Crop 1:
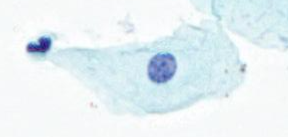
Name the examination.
Cervical cytology, Papanicolaou stain.
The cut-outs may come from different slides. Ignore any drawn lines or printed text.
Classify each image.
Interpretation: ASC-US.
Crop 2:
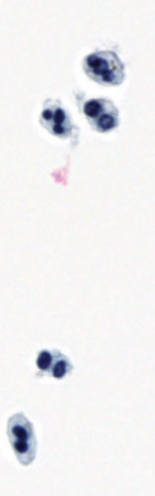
Interpretation: polymorphonuclear neutrophil(s).
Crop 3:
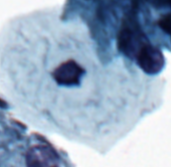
Seen here: superficial squamous cell(s) (category: normal cellular component).
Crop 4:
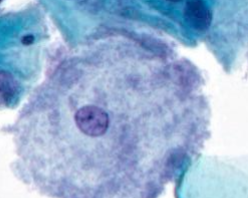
Shift in flora suggestive of bacterial vaginosis.
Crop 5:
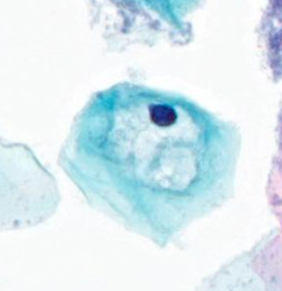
ASC-US. Category: epithelial cell abnormality, squamous.
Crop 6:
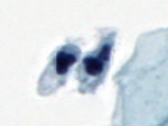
Interpretation: polymorphonuclear neutrophil(s).